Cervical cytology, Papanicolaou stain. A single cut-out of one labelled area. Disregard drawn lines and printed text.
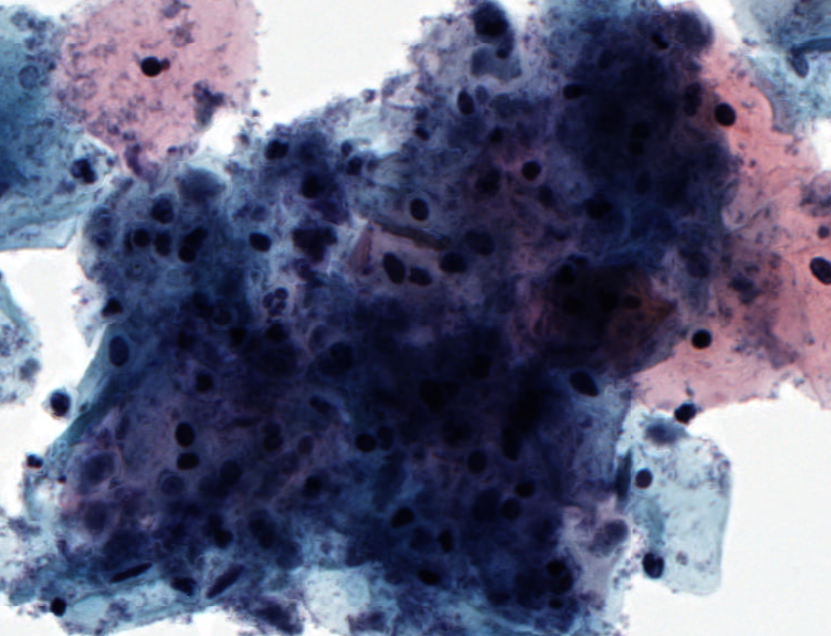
Read as Gardnerella vaginalis (shift in flora suggestive of bacterial vaginosis).